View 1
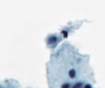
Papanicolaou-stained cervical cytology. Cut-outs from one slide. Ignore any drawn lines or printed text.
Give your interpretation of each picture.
Seen here: Trichomonas vaginalis (category: organism).
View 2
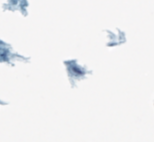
Trichomonas vaginalis. Category: organism.
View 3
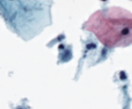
Seen here: Trichomonas vaginalis (category: organism).